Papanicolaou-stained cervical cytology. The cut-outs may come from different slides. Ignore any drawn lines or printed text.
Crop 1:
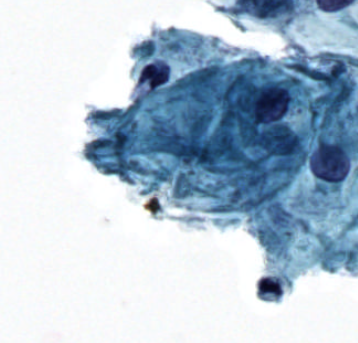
Interpretation: intermediate squamous cell(s).
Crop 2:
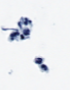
Neutrophil(s).
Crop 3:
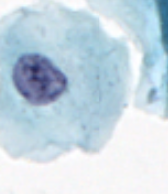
Read as ASC-US.
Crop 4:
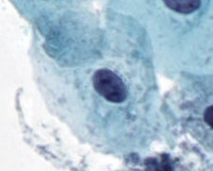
Intermediate squamous cell(s). Category: normal cellular component.
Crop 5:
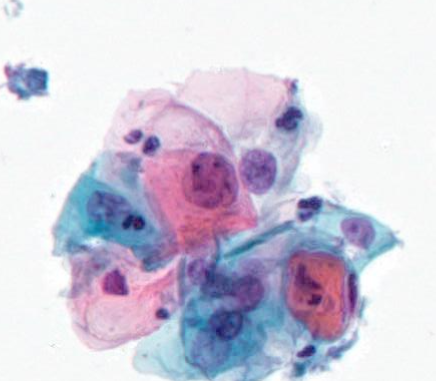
Interpretation: ASC-US.
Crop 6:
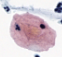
Seen here: superficial squamous cell(s) (category: normal cellular component).
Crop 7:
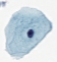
Read as intermediate squamous cell(s).
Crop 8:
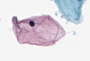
Read as superficial squamous cell(s).